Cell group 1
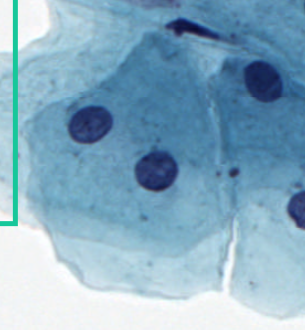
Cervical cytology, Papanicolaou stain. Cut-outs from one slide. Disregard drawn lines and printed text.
Finding: intermediate squamous cell(s)
Category: normal cellular component
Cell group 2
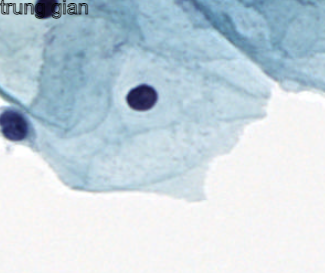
Finding: intermediate squamous cell(s)
Category: normal cellular component
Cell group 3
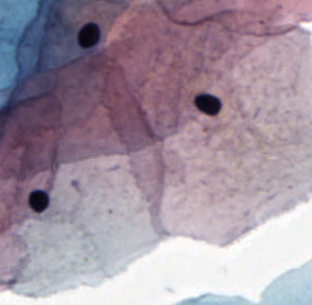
Finding: superficial squamous cell(s)
Category: normal cellular component
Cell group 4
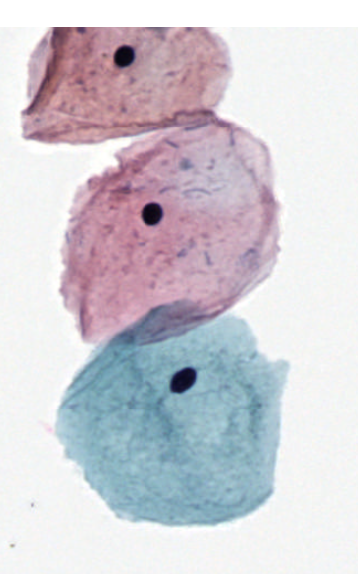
Finding: superficial squamous cell(s)
Category: normal cellular component
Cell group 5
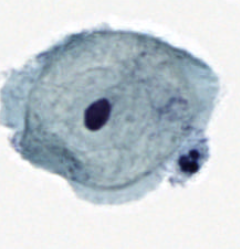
Finding: intermediate squamous cell(s)
Category: normal cellular component
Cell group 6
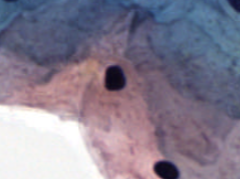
Finding: superficial squamous cell(s)
Category: normal cellular component